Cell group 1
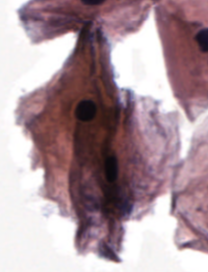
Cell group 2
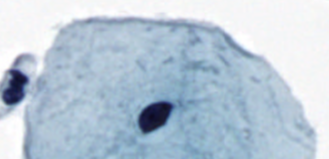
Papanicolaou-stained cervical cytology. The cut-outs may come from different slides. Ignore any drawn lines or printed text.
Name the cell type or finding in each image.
Cell group 1: superficial squamous cell(s)
Cell group 2: superficial squamous cell(s)